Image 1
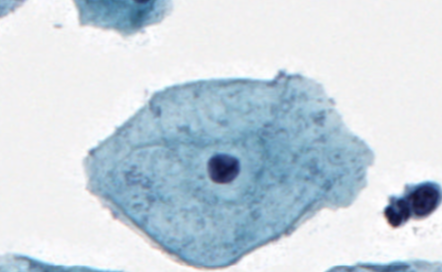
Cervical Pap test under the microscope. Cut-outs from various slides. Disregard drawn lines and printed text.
The finding here is intermediate squamous cell(s).
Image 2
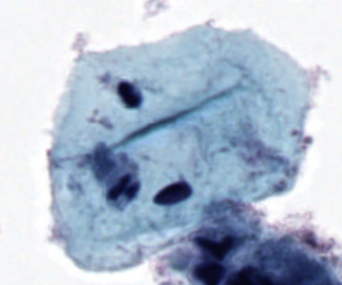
Seen here: superficial squamous cell(s) (category: normal cellular component).
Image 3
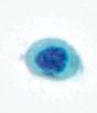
Seen here: squamous metaplasia (category: non-neoplastic finding).
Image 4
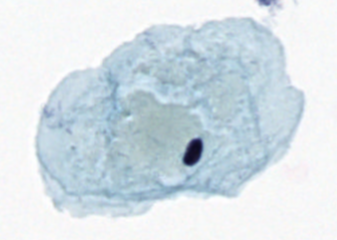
Superficial squamous cell(s).
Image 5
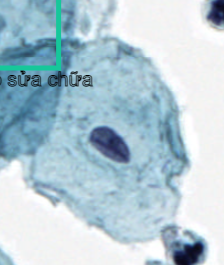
Read as intermediate squamous cell(s).
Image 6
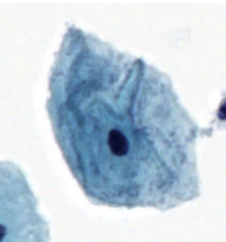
This shows intermediate squamous cell(s).